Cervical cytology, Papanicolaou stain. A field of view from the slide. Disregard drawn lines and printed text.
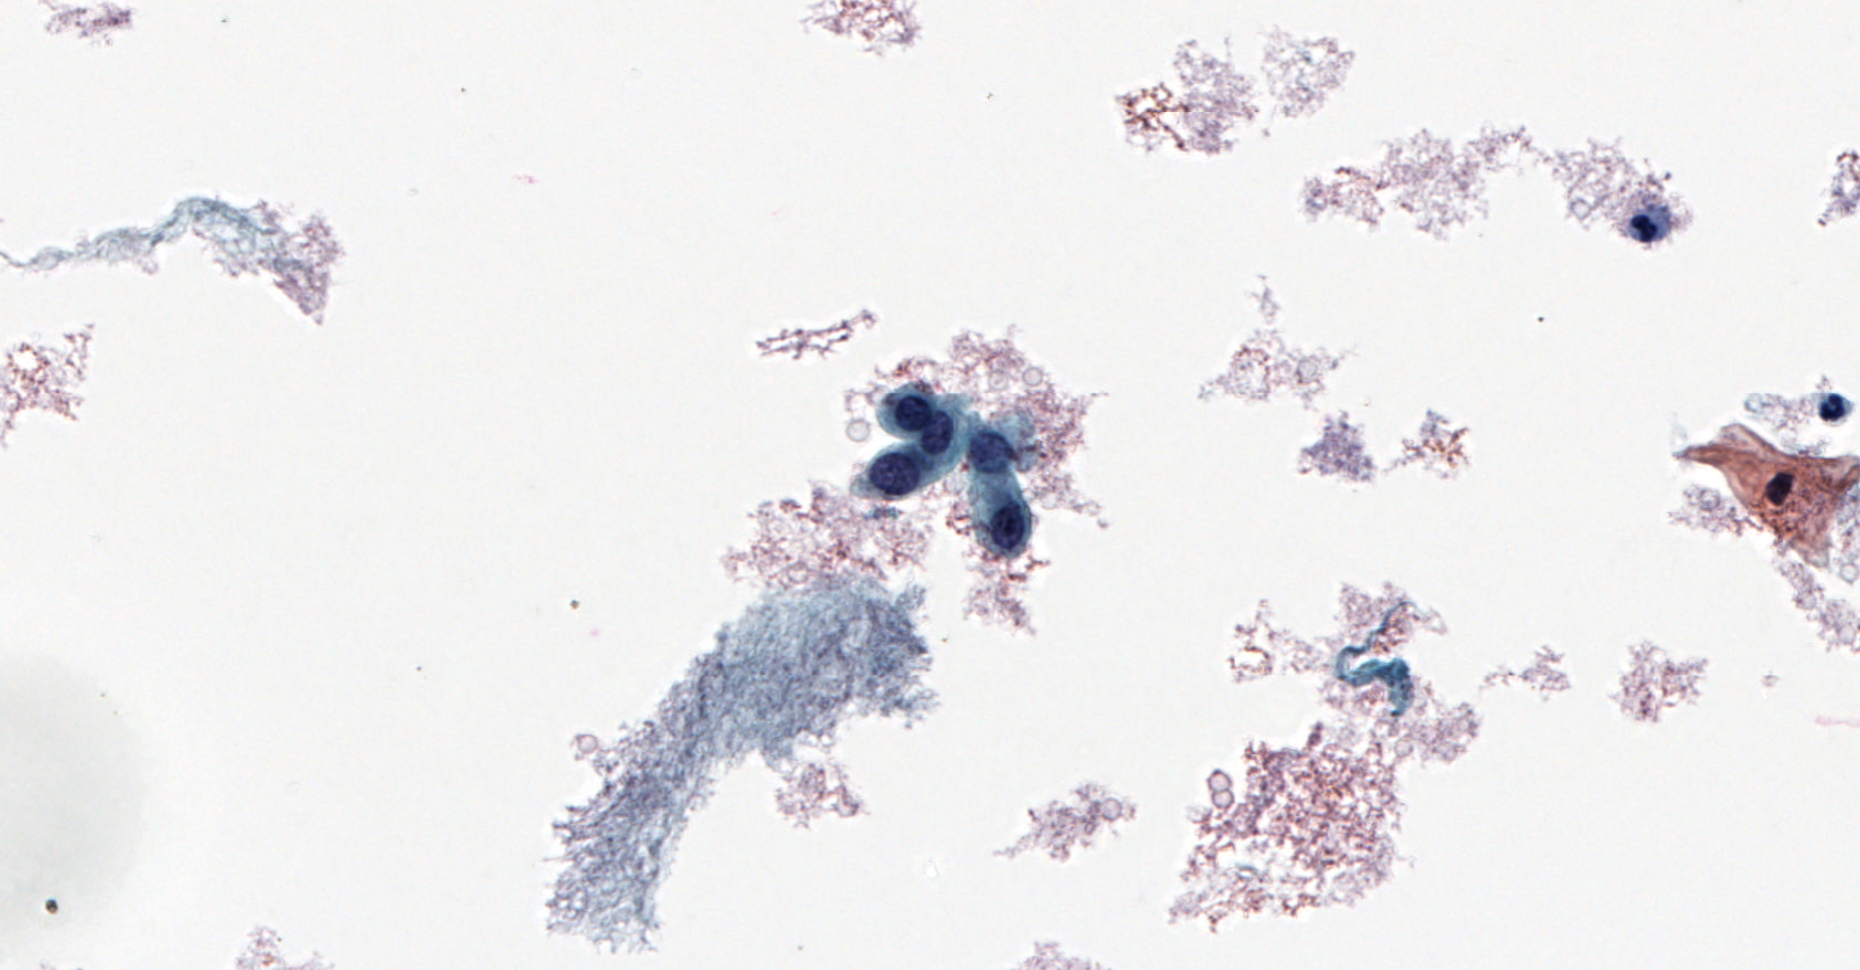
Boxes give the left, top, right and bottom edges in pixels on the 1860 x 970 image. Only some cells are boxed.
HSIL at left=767, top=301, right=1163, bottom=649
Keratotic change at left=1643, top=375, right=1853, bottom=592